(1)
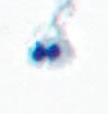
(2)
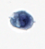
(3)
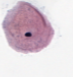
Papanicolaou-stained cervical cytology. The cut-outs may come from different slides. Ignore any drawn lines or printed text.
Image 1: neutrophil(s)
Image 2: ASC-H
Image 3: superficial squamous cell(s)